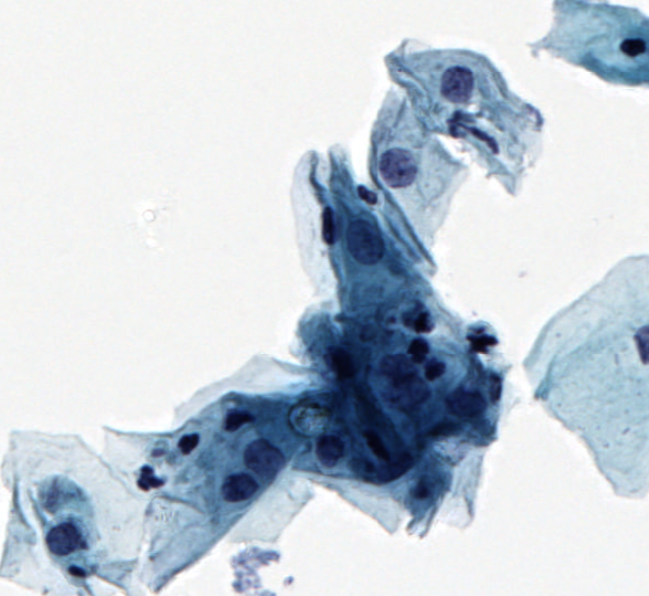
Papanicolaou-stained cervical cytology.
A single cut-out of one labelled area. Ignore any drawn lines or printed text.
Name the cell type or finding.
This shows intermediate squamous cell(s).